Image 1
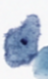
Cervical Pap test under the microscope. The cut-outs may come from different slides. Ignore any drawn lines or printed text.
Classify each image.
Gardnerella vaginalis (shift in flora suggestive of bacterial vaginosis). Category: organism.
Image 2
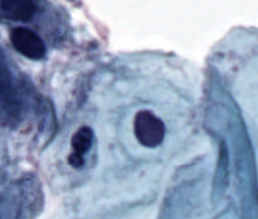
Intermediate squamous cell(s). Category: normal cellular component.
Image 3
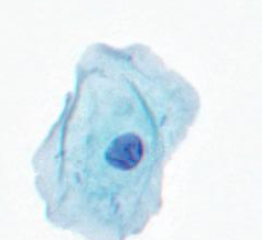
This shows intermediate squamous cell(s).
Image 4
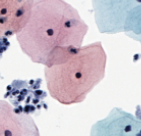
Superficial squamous cell(s). Category: normal cellular component.
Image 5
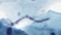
Fungal organisms morphologically consistent with Candida spp. Category: organism.